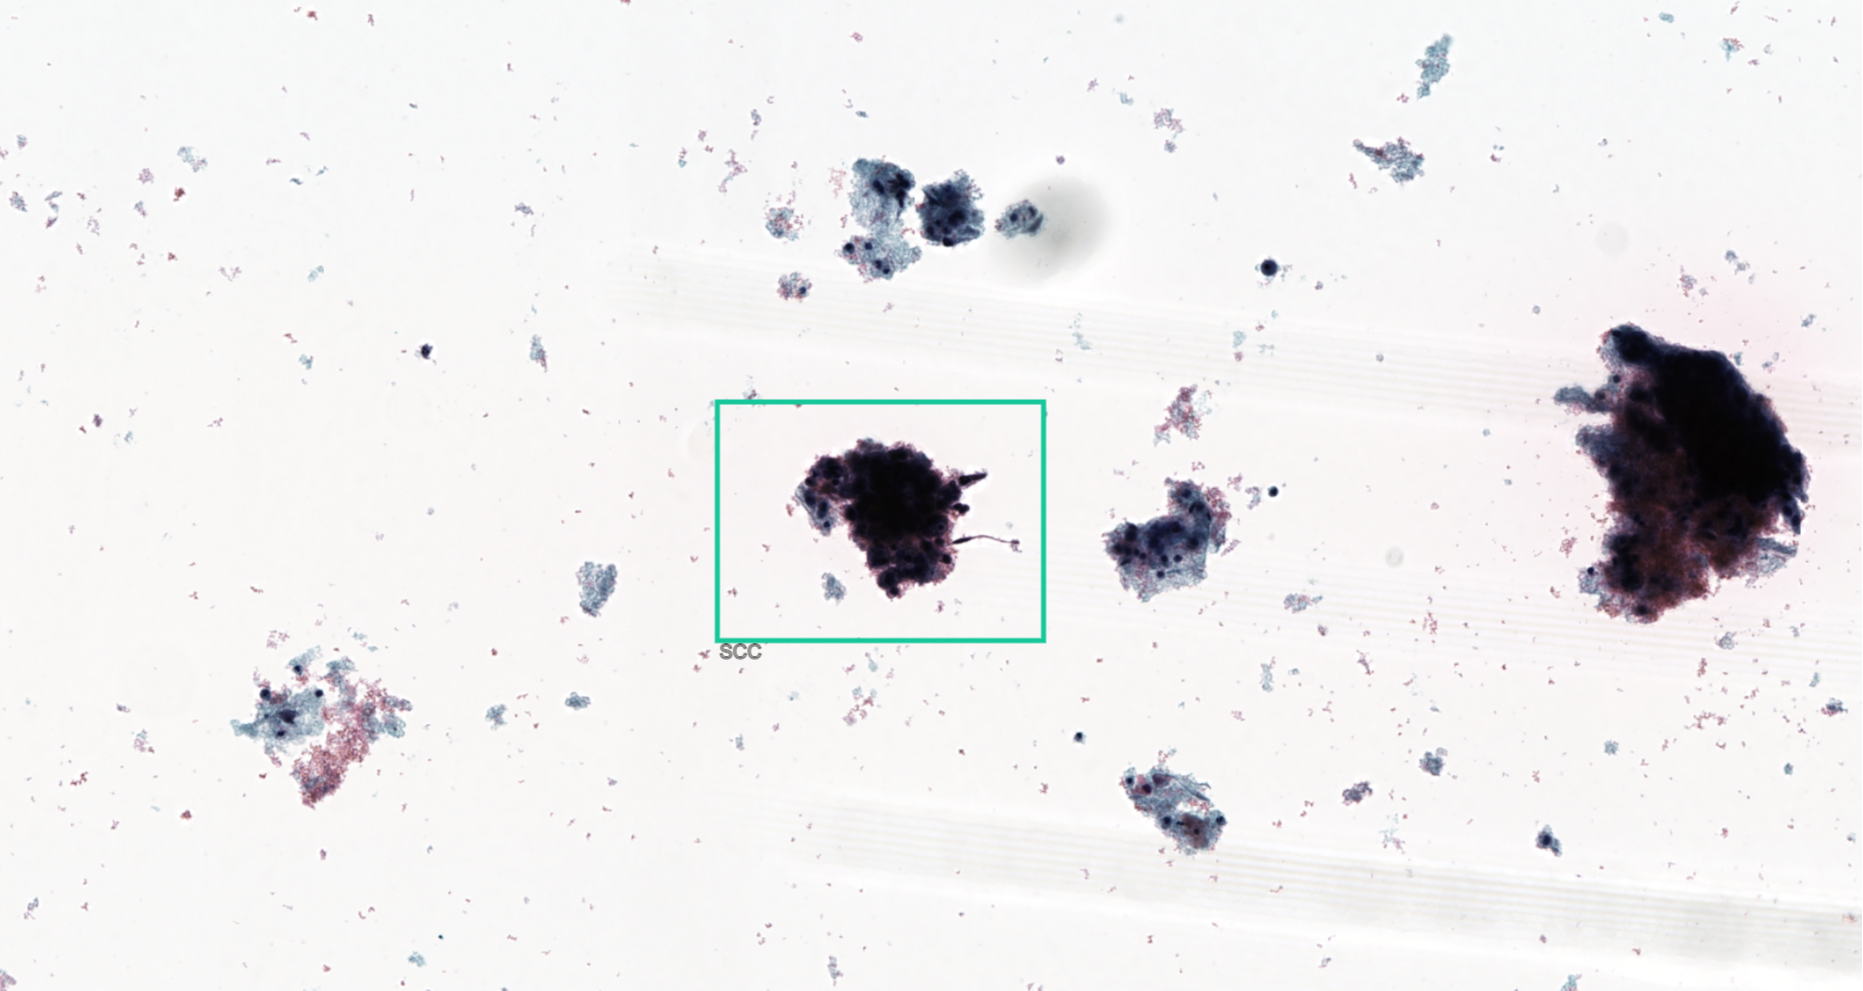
Pap test, light microscopy.
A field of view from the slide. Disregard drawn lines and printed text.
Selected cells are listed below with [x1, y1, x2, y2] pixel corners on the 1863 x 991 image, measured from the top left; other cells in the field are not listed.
- [718, 402, 1044, 641]: squamous cell carcinoma